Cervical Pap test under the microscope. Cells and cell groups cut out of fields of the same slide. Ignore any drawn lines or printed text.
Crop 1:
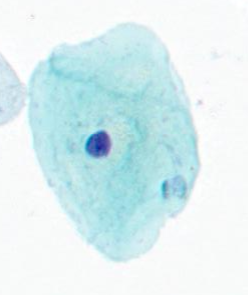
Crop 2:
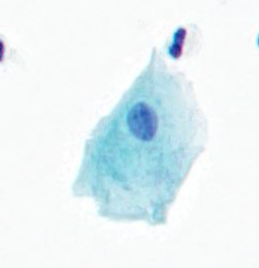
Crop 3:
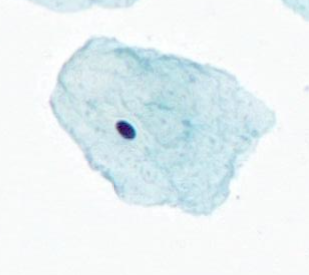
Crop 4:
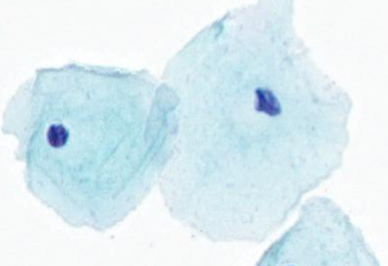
Crop 1: intermediate squamous cell(s)
Crop 2: intermediate squamous cell(s)
Crop 3: superficial squamous cell(s)
Crop 4: intermediate squamous cell(s)